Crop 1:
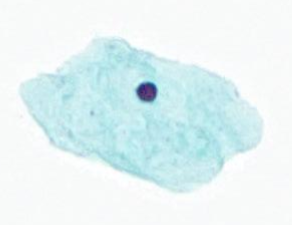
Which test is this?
Gynecologic cytology (Pap test).
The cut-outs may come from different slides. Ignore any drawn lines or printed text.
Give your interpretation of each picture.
Read as superficial squamous cell(s).
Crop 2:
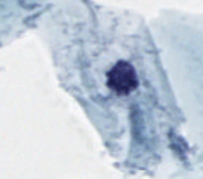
Superficial squamous cell(s). Category: normal cellular component.
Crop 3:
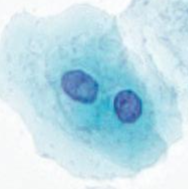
The finding here is intermediate squamous cell(s).
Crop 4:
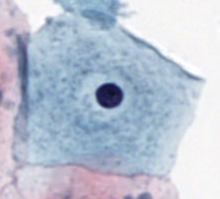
The finding here is intermediate squamous cell(s).